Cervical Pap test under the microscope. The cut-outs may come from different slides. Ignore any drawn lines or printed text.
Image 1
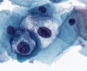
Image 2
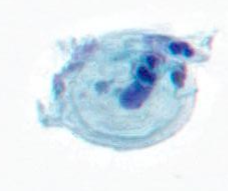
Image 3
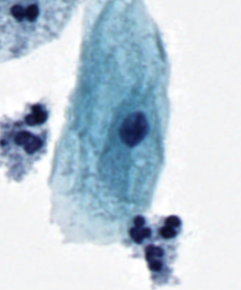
Image 1: LSIL
Image 2: squamous cell(s) with a perinuclear halo
Image 3: intermediate squamous cell(s)